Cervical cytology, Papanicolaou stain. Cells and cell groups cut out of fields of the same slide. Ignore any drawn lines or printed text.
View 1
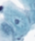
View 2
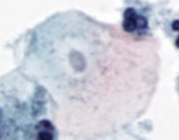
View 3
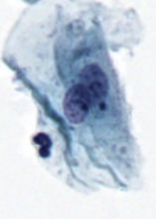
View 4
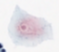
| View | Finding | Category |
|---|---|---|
| 1 | squamous cell(s) with a perinuclear halo | - |
| 2 | squamous cell(s) with a perinuclear halo | - |
| 3 | intermediate squamous cell(s) | normal cellular component |
| 4 | squamous cell(s) with a perinuclear halo | - |